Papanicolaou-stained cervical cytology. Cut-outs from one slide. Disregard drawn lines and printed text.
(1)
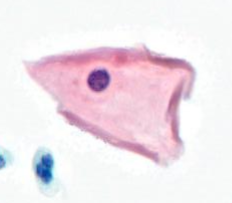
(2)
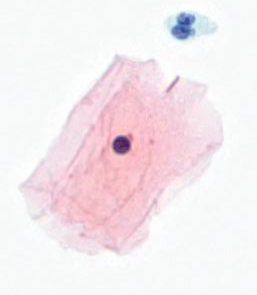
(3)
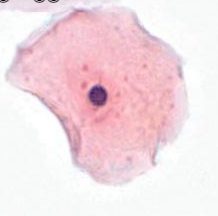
Image 1: superficial squamous cell(s)
Image 2: superficial squamous cell(s)
Image 3: superficial squamous cell(s)